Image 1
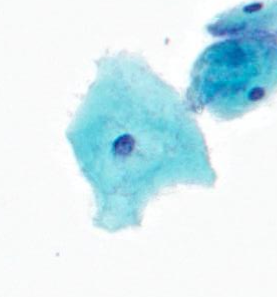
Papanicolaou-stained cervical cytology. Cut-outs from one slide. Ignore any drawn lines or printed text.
Finding: superficial squamous cell(s)
Category: normal cellular component
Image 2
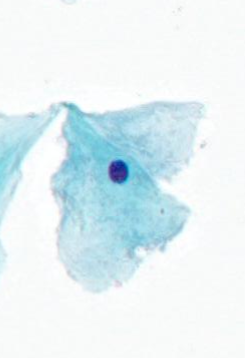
Finding: superficial squamous cell(s)
Category: normal cellular component
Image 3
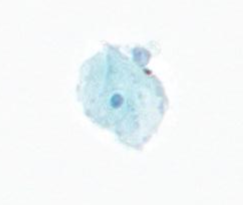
Finding: Trichomonas vaginalis
Category: organism